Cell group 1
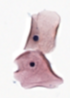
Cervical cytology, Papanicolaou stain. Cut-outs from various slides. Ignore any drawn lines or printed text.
Read as superficial squamous cell(s).
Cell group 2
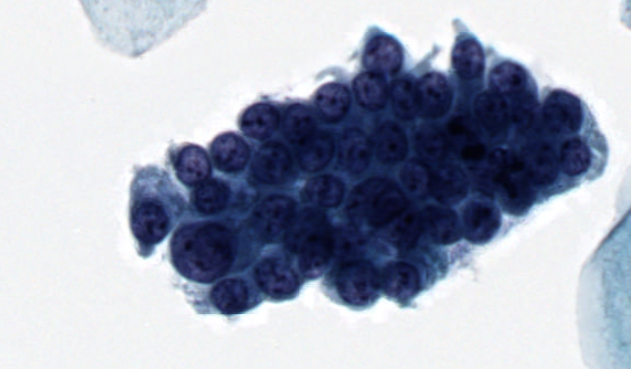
Endocervical glandular cell(s).
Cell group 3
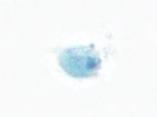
Interpretation: Trichomonas vaginalis.
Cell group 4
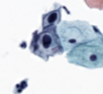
Low-grade squamous intraepithelial lesion (LSIL). Category: epithelial cell abnormality, squamous.
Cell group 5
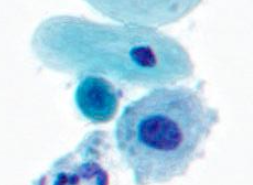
Squamous metaplasia.